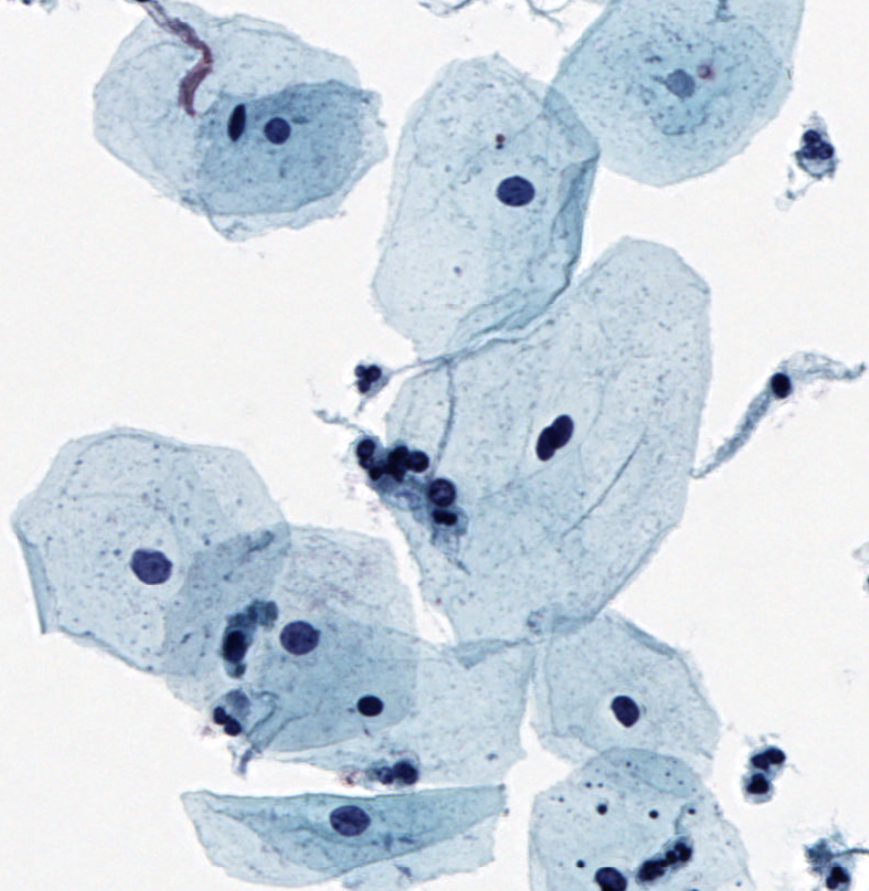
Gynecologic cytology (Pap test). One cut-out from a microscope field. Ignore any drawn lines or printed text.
Finding: intermediate squamous cell(s)
Category: normal cellular component